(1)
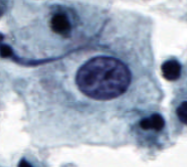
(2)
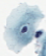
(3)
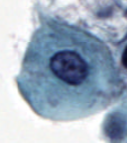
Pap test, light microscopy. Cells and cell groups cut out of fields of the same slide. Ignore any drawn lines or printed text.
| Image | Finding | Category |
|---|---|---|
| 1 | squamous cell(s) with repair | non-neoplastic finding |
| 2 | squamous cell(s) with repair | non-neoplastic finding |
| 3 | parabasal cell(s) | normal cellular component |